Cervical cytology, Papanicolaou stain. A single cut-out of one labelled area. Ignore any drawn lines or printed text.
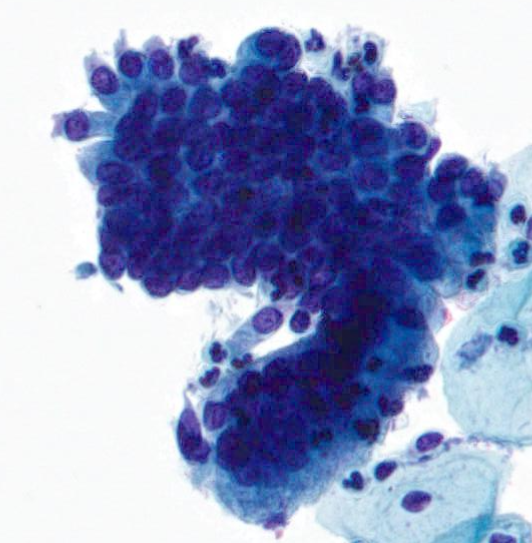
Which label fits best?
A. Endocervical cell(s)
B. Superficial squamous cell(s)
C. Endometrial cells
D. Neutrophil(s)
A. Endocervical cell(s)